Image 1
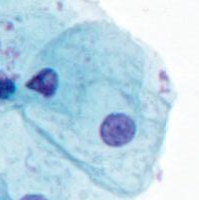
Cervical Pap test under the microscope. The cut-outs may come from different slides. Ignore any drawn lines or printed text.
Finding: intermediate squamous cell(s)
Category: normal cellular component
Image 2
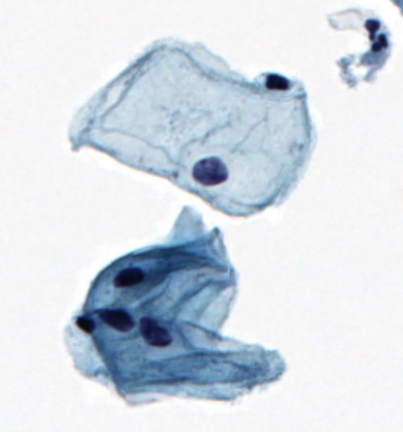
Finding: intermediate squamous cell(s)
Category: normal cellular component
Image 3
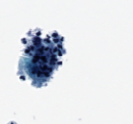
Finding: neutrophil(s)
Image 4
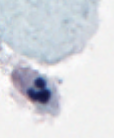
Finding: neutrophil(s)
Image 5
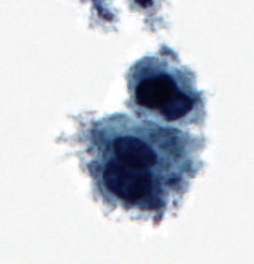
Finding: HSIL
Category: epithelial cell abnormality, squamous
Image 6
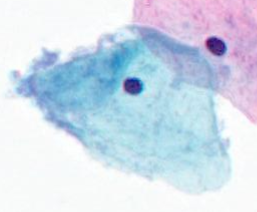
Finding: intermediate squamous cell(s)
Category: normal cellular component
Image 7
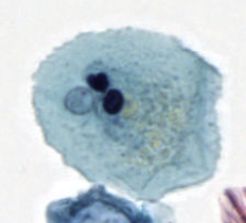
Finding: superficial squamous cell(s)
Category: normal cellular component
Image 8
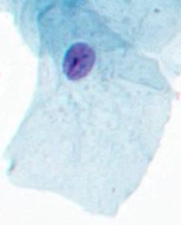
Finding: intermediate squamous cell(s)
Category: normal cellular component